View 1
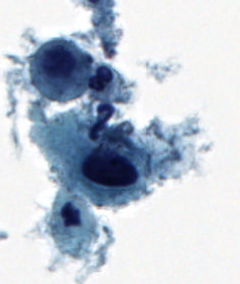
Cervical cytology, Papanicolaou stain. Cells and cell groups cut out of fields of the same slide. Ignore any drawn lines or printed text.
Finding: low-grade squamous intraepithelial lesion (LSIL)
Category: epithelial cell abnormality, squamous
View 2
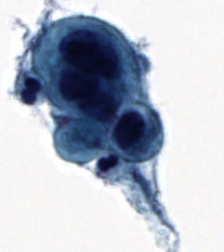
Finding: HSIL
Category: epithelial cell abnormality, squamous
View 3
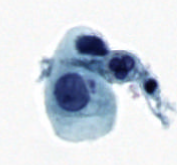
Finding: parabasal cell(s)
Category: normal cellular component
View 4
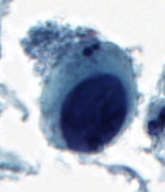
Finding: HSIL
Category: epithelial cell abnormality, squamous
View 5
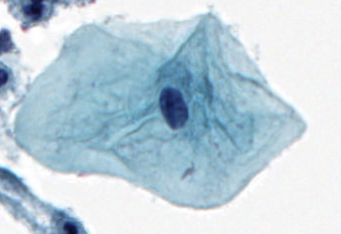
Finding: intermediate squamous cell(s)
Category: normal cellular component
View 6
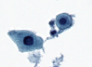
Finding: parabasal cell(s)
Category: normal cellular component
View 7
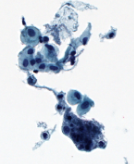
Finding: parabasal cell(s)
Category: normal cellular component
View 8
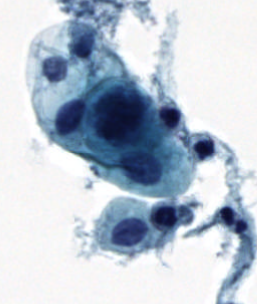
Finding: ASC-H
Category: epithelial cell abnormality, squamous